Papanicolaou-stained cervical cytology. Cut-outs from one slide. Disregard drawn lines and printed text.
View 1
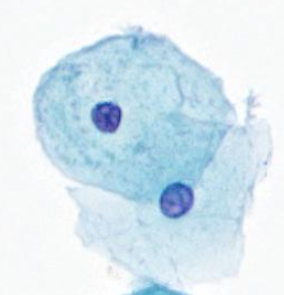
Interpretation: intermediate squamous cell(s).
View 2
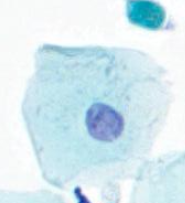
Interpretation: intermediate squamous cell(s).
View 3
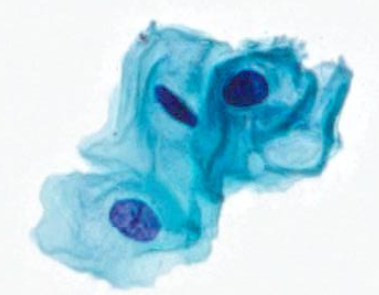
Atypical squamous cells of undetermined significance (ASC-US). Category: epithelial cell abnormality, squamous.